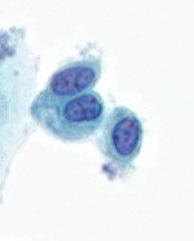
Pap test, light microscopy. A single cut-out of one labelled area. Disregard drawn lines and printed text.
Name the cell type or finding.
Parabasal cell(s). Category: normal cellular component.